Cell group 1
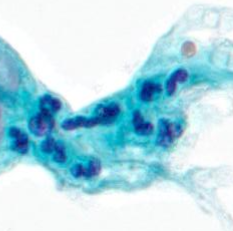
Gynecologic cytology (Pap test).
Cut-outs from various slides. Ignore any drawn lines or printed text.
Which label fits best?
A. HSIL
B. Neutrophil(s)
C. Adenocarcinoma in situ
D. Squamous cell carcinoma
B. Neutrophil(s)
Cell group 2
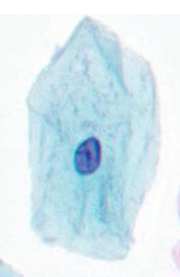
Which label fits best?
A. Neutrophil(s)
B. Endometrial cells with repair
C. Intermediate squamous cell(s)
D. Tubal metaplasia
C. Intermediate squamous cell(s)